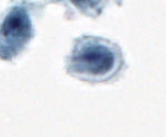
Pap test, light microscopy.
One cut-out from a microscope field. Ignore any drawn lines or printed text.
{"finding": "neutrophil(s)"}